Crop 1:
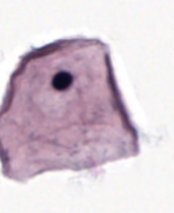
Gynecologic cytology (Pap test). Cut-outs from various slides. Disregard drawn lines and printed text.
Finding: superficial squamous cell(s)
Category: normal cellular component
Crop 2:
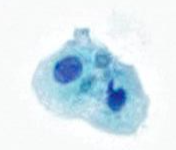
Finding: parabasal cell(s)
Category: normal cellular component
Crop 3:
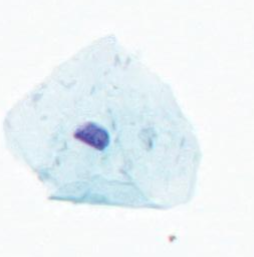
Finding: intermediate squamous cell(s)
Category: normal cellular component
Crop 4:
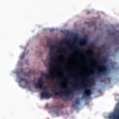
Finding: shift in flora suggestive of bacterial vaginosis
Category: organism